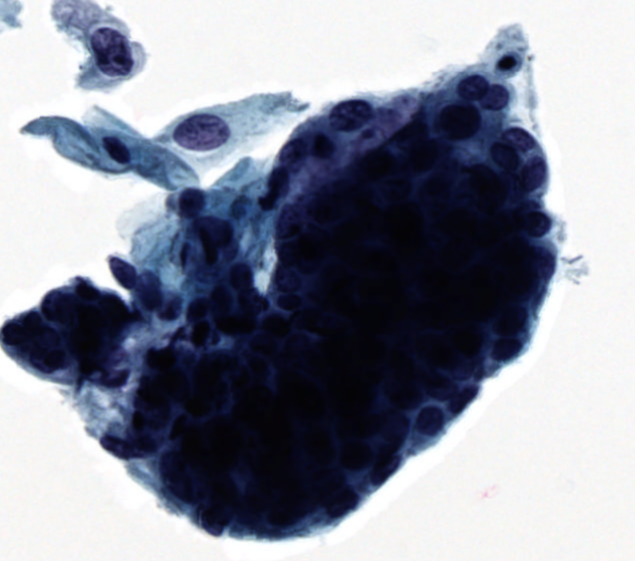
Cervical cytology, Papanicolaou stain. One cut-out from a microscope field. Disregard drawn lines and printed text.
{"finding": "ASC-H", "category": "epithelial cell abnormality, squamous"}